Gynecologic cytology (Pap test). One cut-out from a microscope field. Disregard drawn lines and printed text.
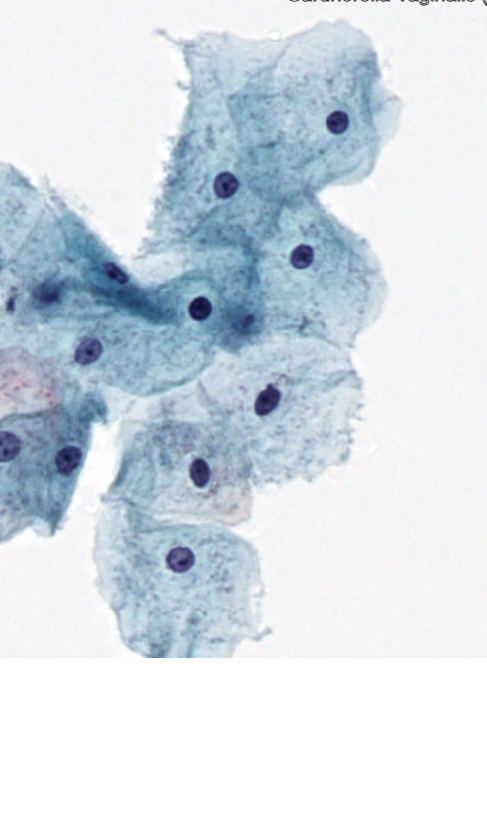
This shows Gardnerella vaginalis.